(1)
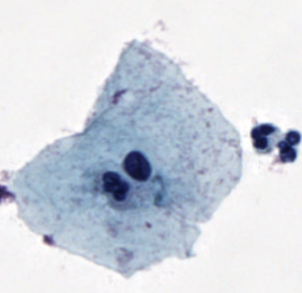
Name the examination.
Gynecologic cytology (Pap test).
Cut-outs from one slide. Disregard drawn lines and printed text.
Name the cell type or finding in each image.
Intermediate squamous cell(s). Category: normal cellular component.
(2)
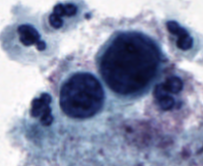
The finding here is ASC-H.
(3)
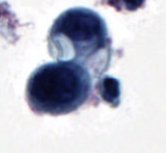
Interpretation: ASC-H.
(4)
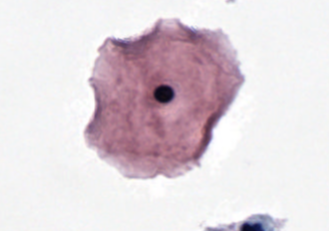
Superficial squamous cell(s). Category: normal cellular component.
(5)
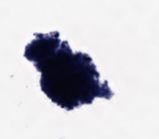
Seen here: Actinomyces spp. (category: organism).
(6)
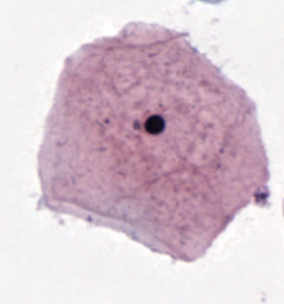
Superficial squamous cell(s). Category: normal cellular component.
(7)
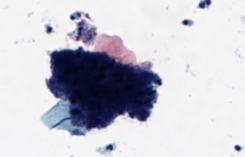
Actinomyces spp. Category: organism.
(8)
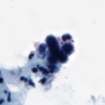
This shows ASC-H.